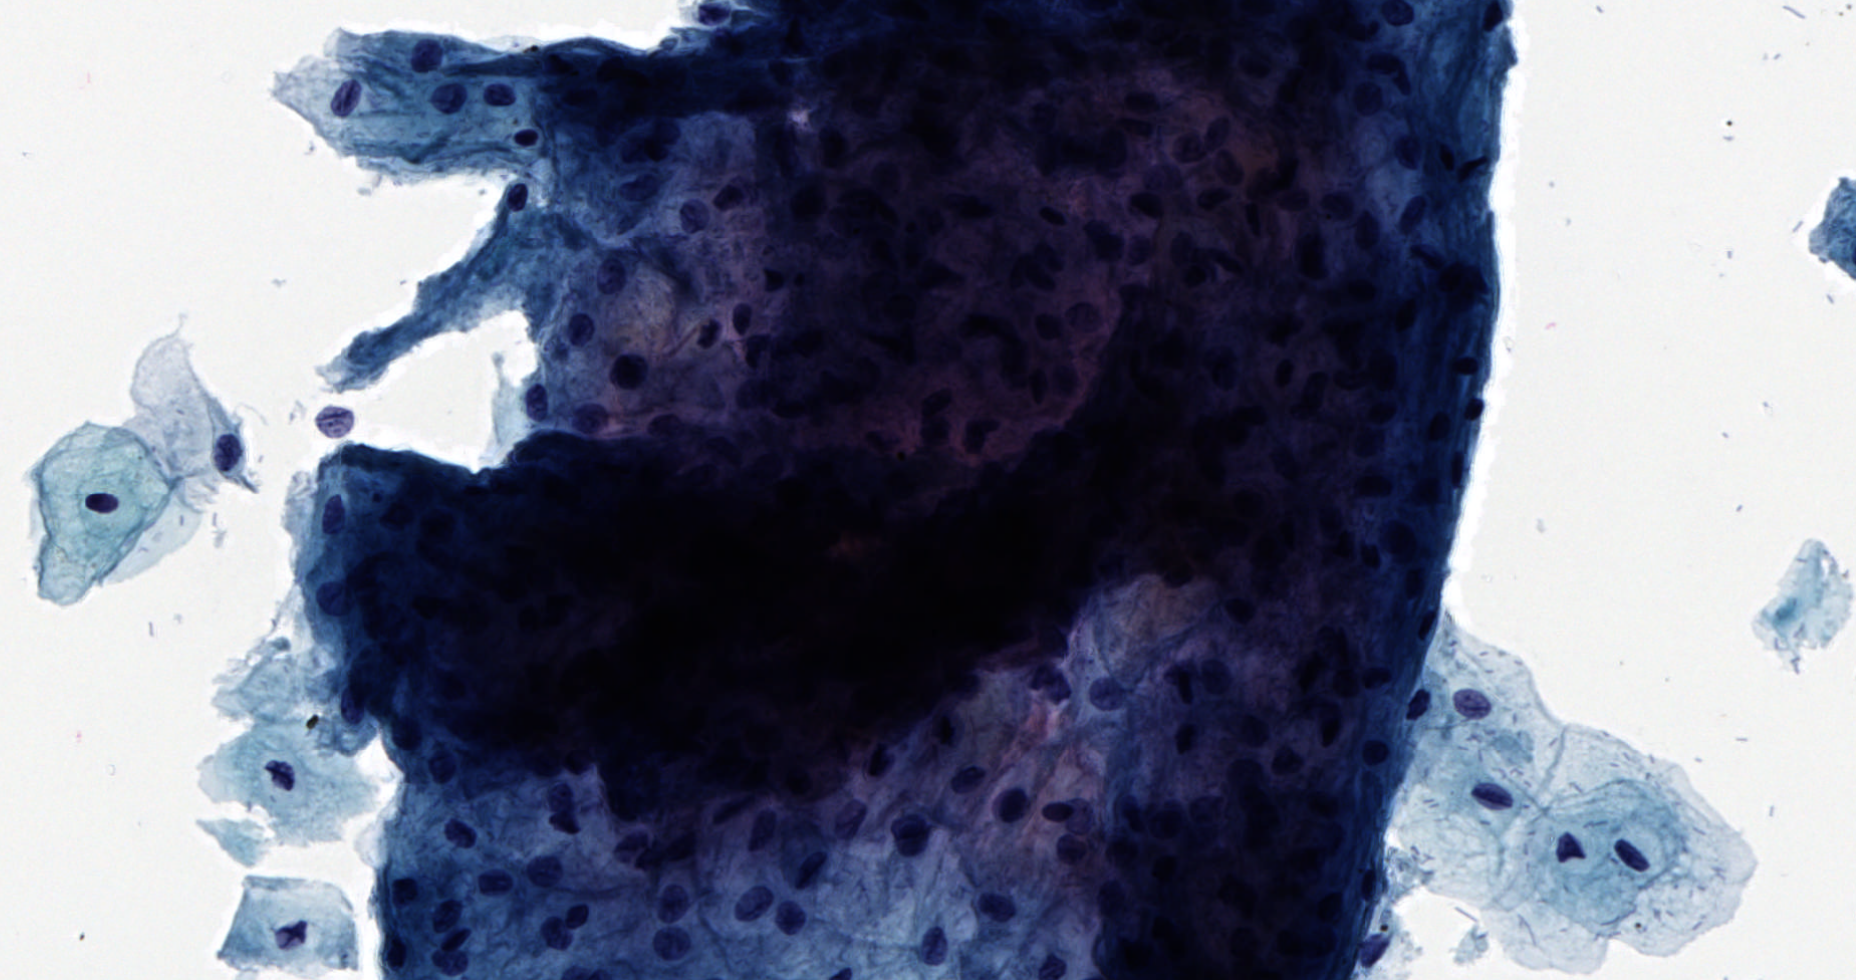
Cervical Pap test under the microscope.
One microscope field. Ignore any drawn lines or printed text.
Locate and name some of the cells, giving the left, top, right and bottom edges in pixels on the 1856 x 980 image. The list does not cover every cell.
1. Intermediate squamous cell(s): left=18, top=301, right=279, bottom=646